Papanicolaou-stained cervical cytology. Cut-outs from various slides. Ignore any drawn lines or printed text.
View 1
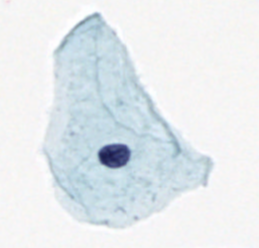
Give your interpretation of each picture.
This shows intermediate squamous cell(s).
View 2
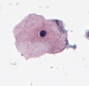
The finding here is superficial squamous cell(s).
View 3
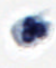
Read as neutrophil(s).
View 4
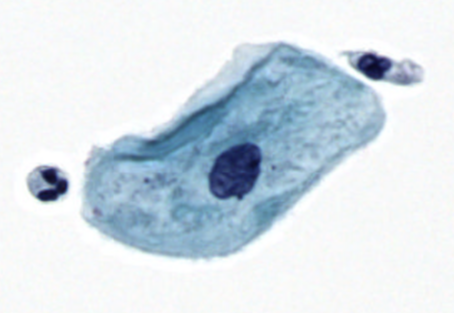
Seen here: intermediate squamous cell(s) (category: normal cellular component).
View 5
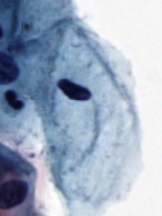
Read as superficial squamous cell(s).
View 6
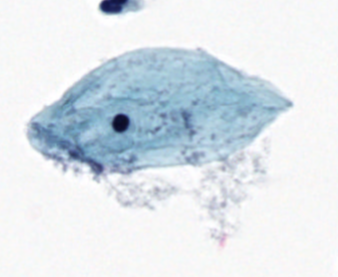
Superficial squamous cell(s). Category: normal cellular component.